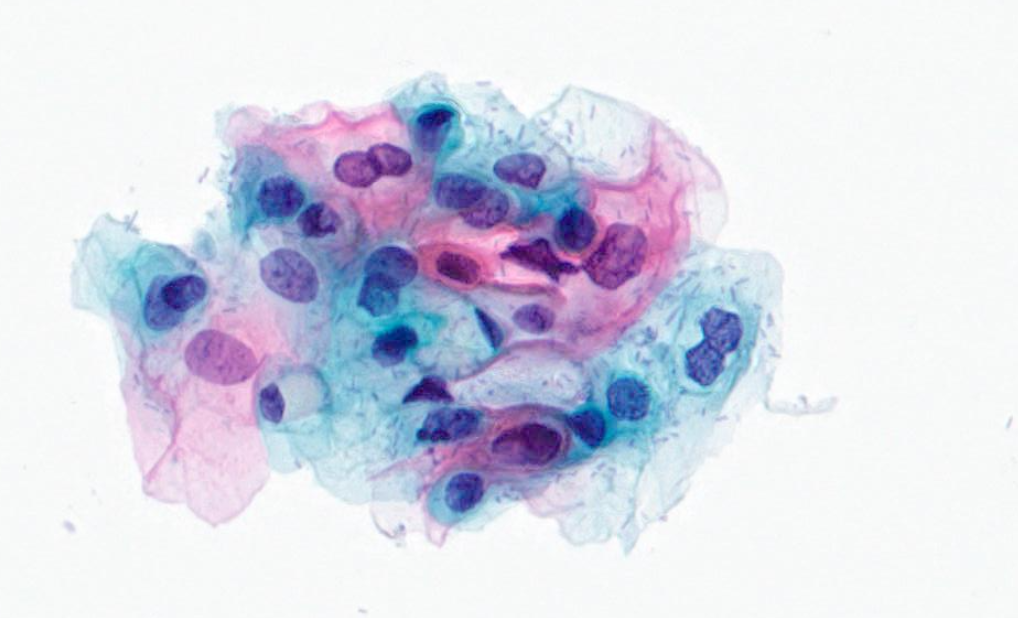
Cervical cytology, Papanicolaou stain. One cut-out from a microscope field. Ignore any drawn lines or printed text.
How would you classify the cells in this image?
Interpretation: low-grade squamous intraepithelial lesion (LSIL).